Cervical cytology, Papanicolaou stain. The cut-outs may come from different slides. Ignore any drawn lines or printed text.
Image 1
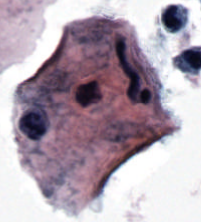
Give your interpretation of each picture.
Interpretation: superficial squamous cell(s).
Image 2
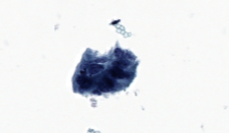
Seen here: atypical glandular cells, favor neoplastic (category: epithelial cell abnormality, glandular).
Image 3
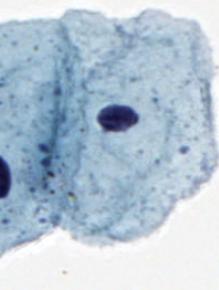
Interpretation: intermediate squamous cell(s).
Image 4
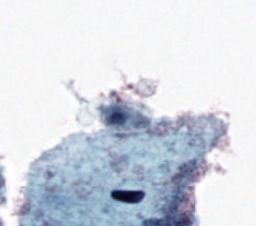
Seen here: Trichomonas vaginalis (category: organism).